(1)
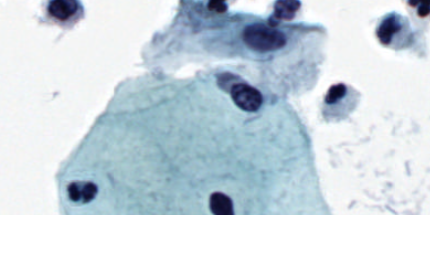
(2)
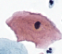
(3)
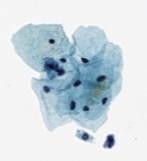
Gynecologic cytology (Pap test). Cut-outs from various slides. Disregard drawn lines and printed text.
Image 1: superficial squamous cell(s)
Image 2: superficial squamous cell(s)
Image 3: intermediate squamous cell(s)